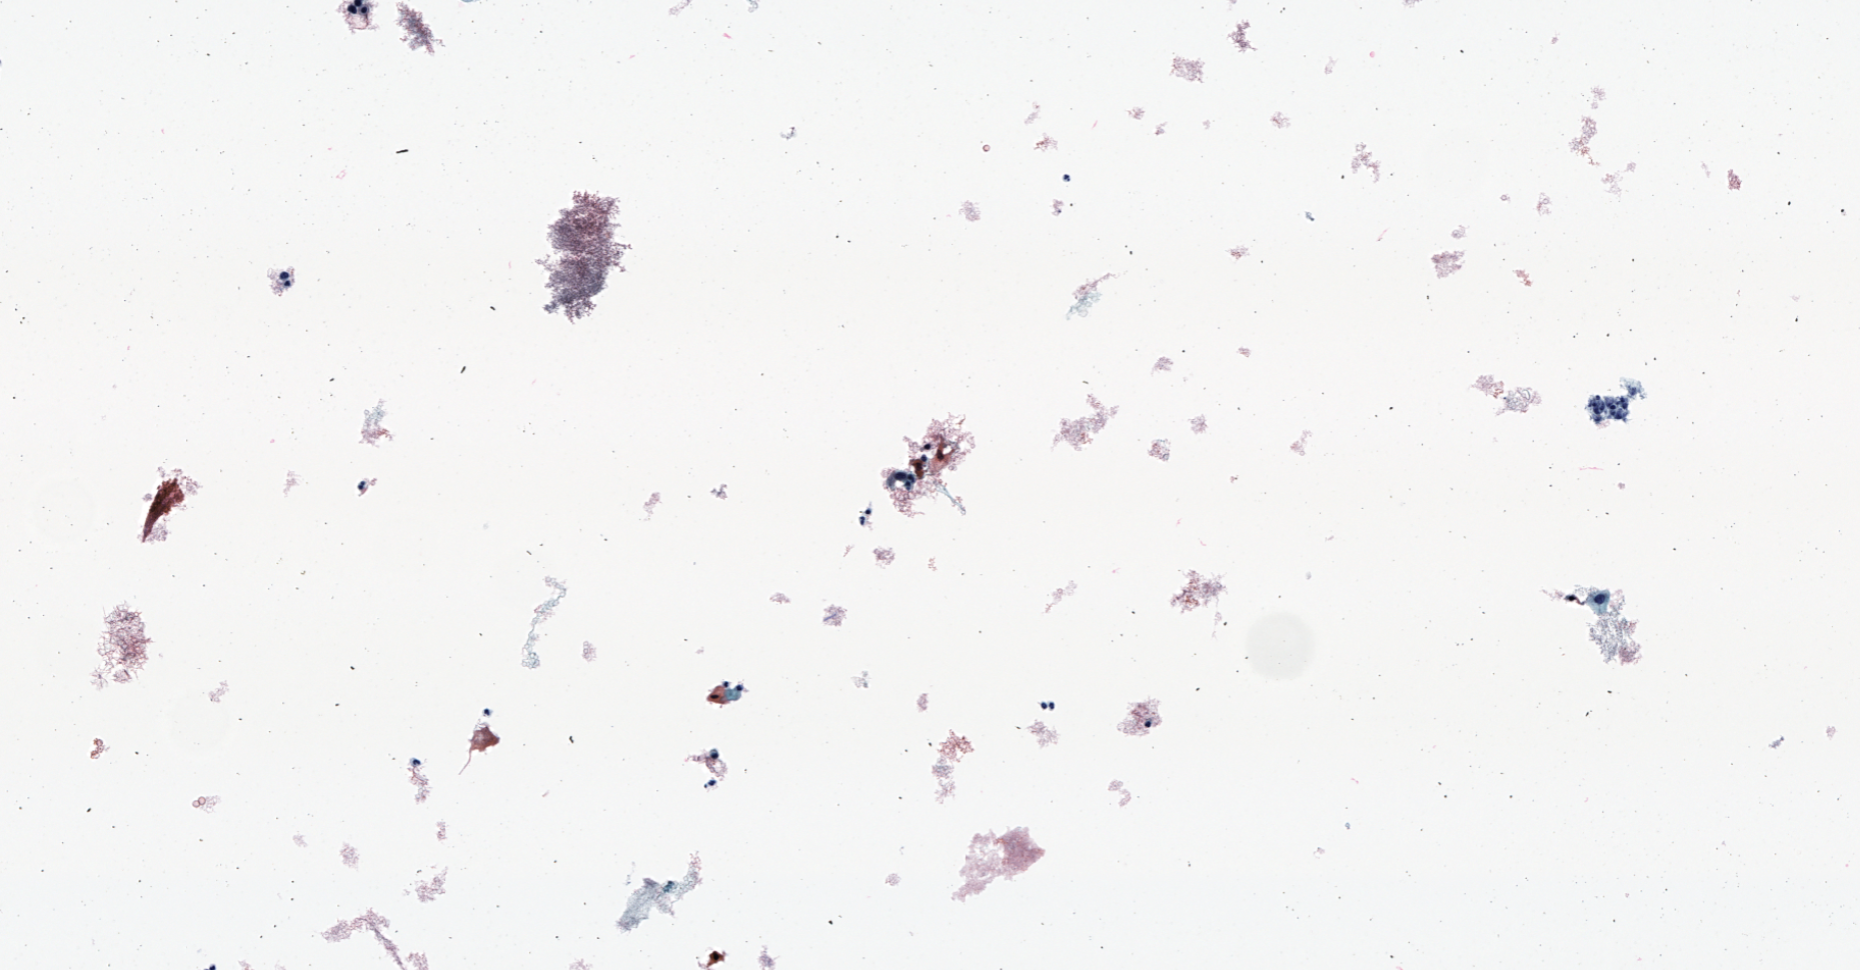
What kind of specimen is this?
Gynecologic cytology (Pap test).
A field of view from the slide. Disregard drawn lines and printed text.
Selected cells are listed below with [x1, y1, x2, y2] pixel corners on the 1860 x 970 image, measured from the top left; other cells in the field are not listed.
1. High-grade squamous intraepithelial lesion (HSIL): [846, 380, 1004, 549]
2. Lymphocyte(s): [1019, 684, 1068, 731]